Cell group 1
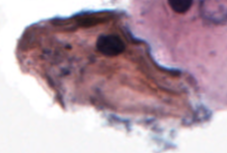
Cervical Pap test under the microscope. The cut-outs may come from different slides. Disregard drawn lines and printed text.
{"finding": "superficial squamous cell(s)", "category": "normal cellular component"}
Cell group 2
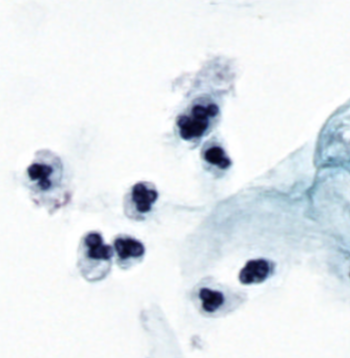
{"finding": "neutrophil(s)"}
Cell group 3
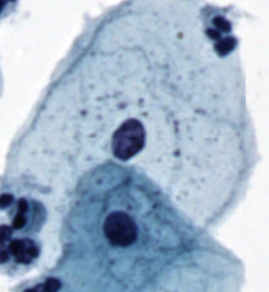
{"finding": "superficial squamous cell(s)", "category": "normal cellular component"}